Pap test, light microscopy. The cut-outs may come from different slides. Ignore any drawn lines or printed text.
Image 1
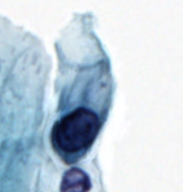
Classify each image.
Read as ASC-US.
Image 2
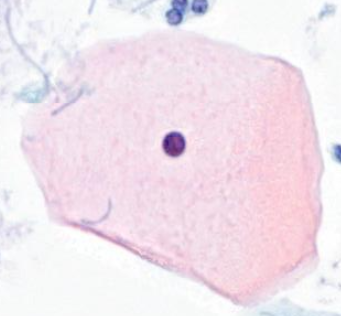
The finding here is superficial squamous cell(s).
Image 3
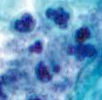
Neutrophil(s).
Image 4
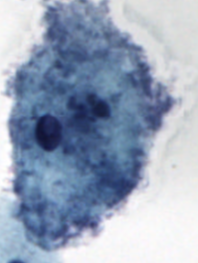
Gardnerella vaginalis (shift in flora suggestive of bacterial vaginosis).